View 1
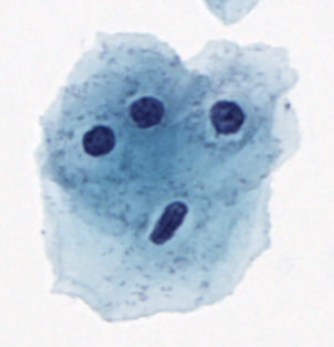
Gynecologic cytology (Pap test).
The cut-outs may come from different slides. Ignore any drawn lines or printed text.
Intermediate squamous cell(s). Category: normal cellular component.
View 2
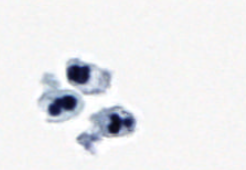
This shows polymorphonuclear neutrophil(s).
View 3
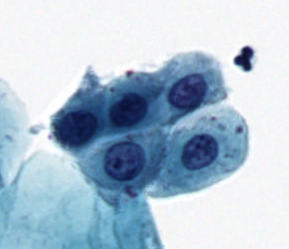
Seen here: parabasal cell(s) (category: normal cellular component).